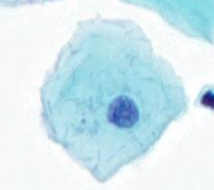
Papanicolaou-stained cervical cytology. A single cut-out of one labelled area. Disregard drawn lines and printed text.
Intermediate squamous cell(s).